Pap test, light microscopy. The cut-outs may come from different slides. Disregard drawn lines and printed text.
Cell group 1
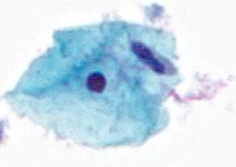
Superficial squamous cell(s).
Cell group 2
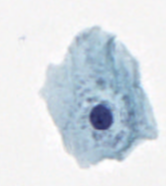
Seen here: intermediate squamous cell(s) (category: normal cellular component).
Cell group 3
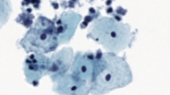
The finding here is shift in flora suggestive of bacterial vaginosis.
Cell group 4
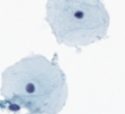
This shows superficial squamous cell(s).
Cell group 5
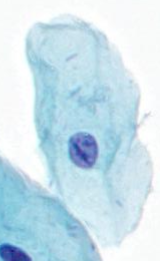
Seen here: intermediate squamous cell(s) (category: normal cellular component).